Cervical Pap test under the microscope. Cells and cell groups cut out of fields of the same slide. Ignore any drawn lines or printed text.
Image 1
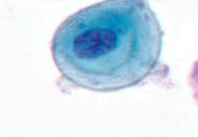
Finding: low-grade squamous intraepithelial lesion (LSIL)
Category: epithelial cell abnormality, squamous
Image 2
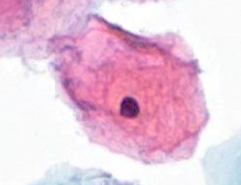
Finding: superficial squamous cell(s)
Category: normal cellular component
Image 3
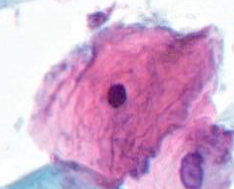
Finding: atypical squamous cells of undetermined significance (ASC-US)
Category: epithelial cell abnormality, squamous